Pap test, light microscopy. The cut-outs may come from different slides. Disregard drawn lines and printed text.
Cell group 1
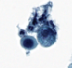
{"finding": "parabasal cell(s)", "category": "normal cellular component"}
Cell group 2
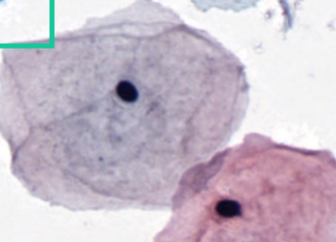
{"finding": "superficial squamous cell(s)", "category": "normal cellular component"}
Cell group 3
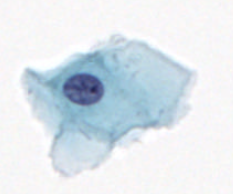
{"finding": "intermediate squamous cell(s)", "category": "normal cellular component"}